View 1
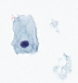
Gynecologic cytology (Pap test).
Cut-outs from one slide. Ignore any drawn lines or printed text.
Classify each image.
The finding here is intermediate squamous cell(s).
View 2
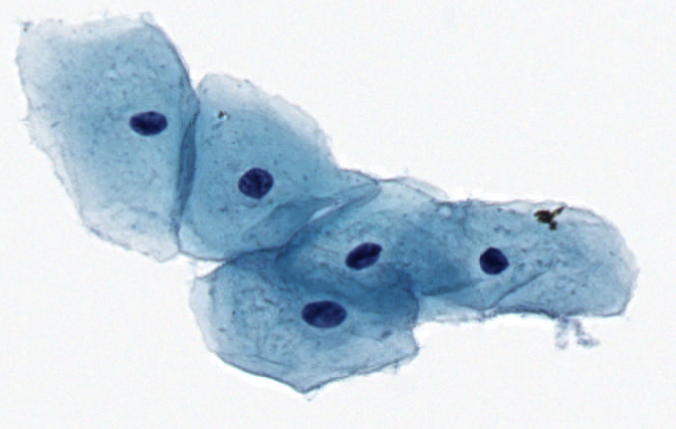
This shows intermediate squamous cell(s).
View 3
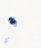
This shows neutrophil(s).
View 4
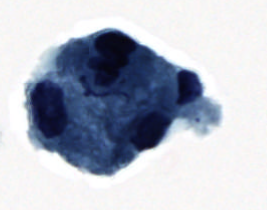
The finding here is squamous metaplasia.